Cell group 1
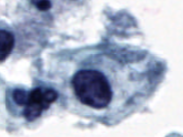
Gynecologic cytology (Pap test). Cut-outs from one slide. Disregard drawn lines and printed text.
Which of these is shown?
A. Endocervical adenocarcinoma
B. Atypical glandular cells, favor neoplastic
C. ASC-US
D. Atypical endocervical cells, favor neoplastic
C. ASC-US
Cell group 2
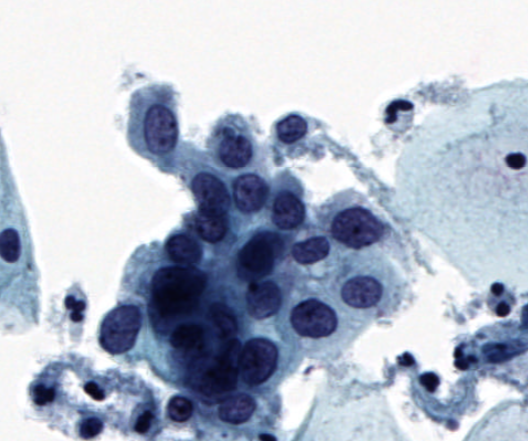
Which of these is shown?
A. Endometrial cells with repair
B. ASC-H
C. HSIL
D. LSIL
B. ASC-H
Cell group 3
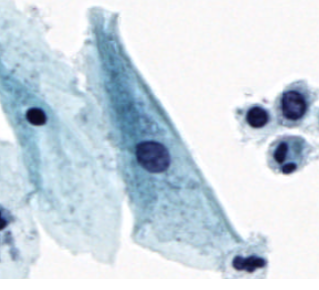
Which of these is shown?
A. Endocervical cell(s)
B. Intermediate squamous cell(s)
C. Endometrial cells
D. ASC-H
B. Intermediate squamous cell(s)